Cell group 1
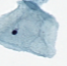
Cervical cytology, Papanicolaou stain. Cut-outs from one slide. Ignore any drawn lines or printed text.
Seen here: superficial squamous cell(s) (category: normal cellular component).
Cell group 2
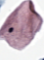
Seen here: superficial squamous cell(s) (category: normal cellular component).
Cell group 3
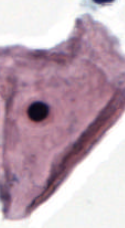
Interpretation: superficial squamous cell(s).
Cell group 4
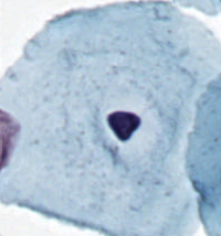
The finding here is intermediate squamous cell(s).
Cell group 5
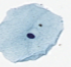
Seen here: superficial squamous cell(s) (category: normal cellular component).